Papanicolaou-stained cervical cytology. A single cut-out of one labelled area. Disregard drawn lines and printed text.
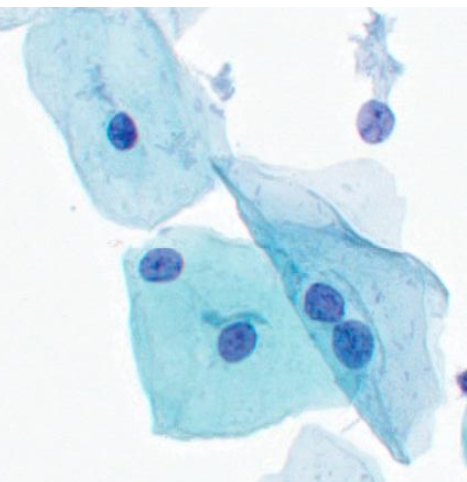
Intermediate squamous cell(s). Category: normal cellular component.